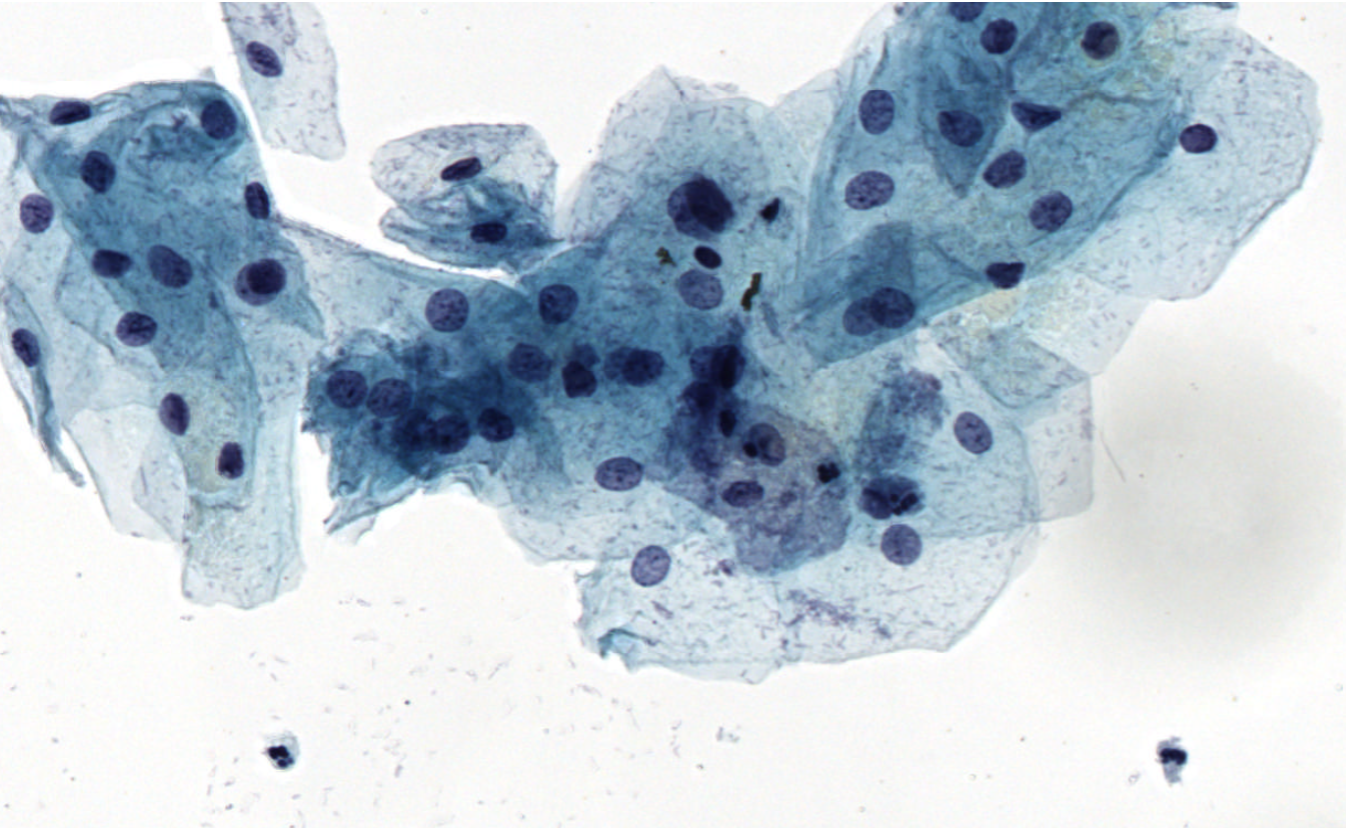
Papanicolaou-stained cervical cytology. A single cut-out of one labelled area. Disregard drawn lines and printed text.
Interpretation: intermediate squamous cell(s).